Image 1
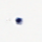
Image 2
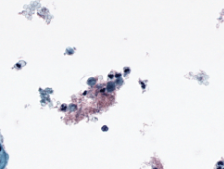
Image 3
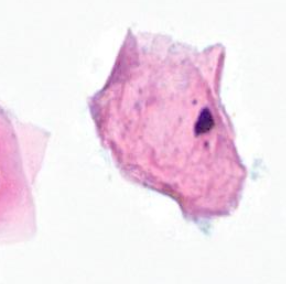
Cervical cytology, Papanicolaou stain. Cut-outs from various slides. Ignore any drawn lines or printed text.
{"image_1": "lymphocyte(s)", "image_2": "Trichomonas vaginalis", "image_3": "superficial squamous cell(s)"}